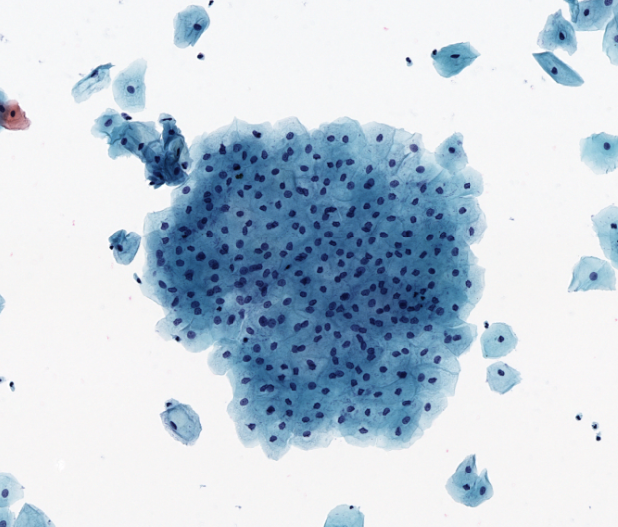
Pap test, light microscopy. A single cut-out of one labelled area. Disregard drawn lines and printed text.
{"finding": "intermediate squamous cell(s)", "category": "normal cellular component"}